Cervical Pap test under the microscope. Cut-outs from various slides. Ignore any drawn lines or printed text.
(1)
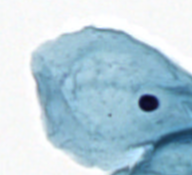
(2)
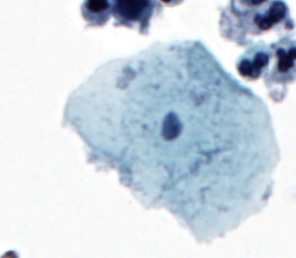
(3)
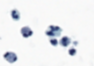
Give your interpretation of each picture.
Image 1: superficial squamous cell(s)
Image 2: superficial squamous cell(s)
Image 3: neutrophil(s)